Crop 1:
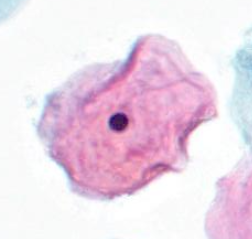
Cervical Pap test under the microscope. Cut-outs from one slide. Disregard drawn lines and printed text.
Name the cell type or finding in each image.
The finding here is superficial squamous cell(s).
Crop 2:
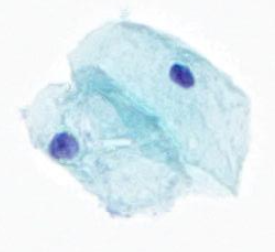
Intermediate squamous cell(s).
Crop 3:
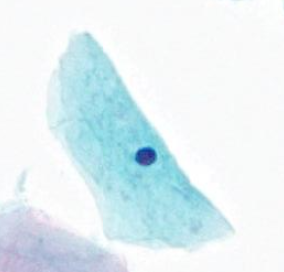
Read as superficial squamous cell(s).
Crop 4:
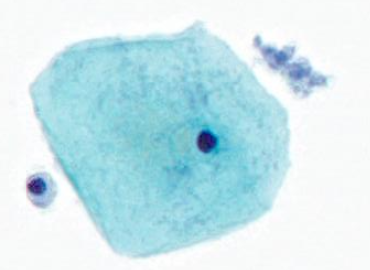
Superficial squamous cell(s). Category: normal cellular component.
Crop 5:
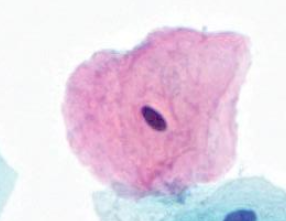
This shows superficial squamous cell(s).